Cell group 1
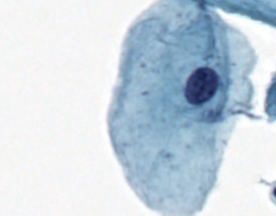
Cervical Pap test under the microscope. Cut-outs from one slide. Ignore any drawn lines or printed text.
Finding: intermediate squamous cell(s)
Category: normal cellular component
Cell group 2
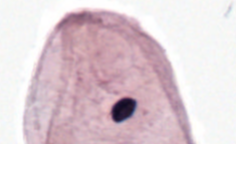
Finding: superficial squamous cell(s)
Category: normal cellular component
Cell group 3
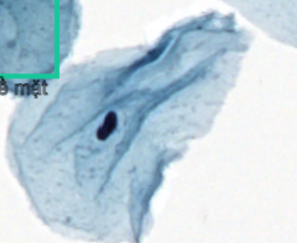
Finding: intermediate squamous cell(s)
Category: normal cellular component